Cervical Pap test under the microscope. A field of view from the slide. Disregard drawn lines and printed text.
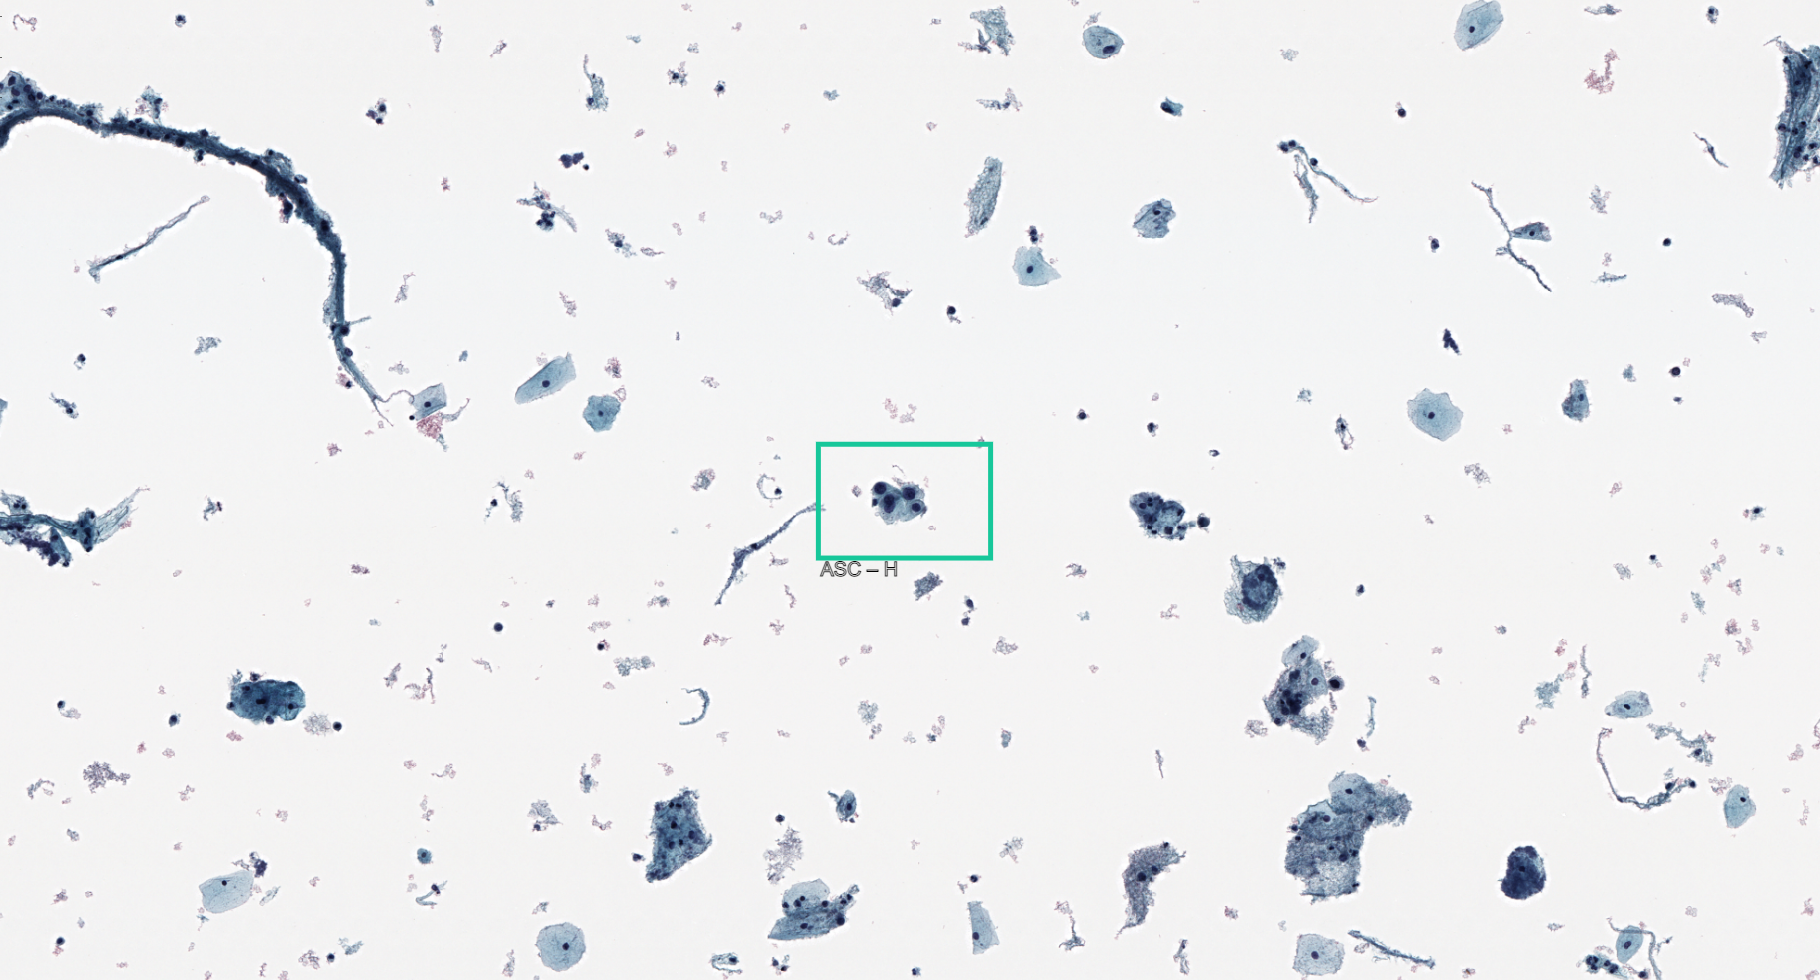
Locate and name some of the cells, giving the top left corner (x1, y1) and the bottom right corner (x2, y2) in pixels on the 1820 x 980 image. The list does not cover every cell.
Gardnerella vaginalis at x1=600, y1=781, x2=751, y2=898
Gardnerella vaginalis at x1=1218, y1=535, x2=1333, y2=645
Gardnerella vaginalis at x1=1284, y1=763, x2=1434, y2=915
Gardnerella vaginalis at x1=1477, y1=819, x2=1573, y2=927